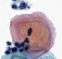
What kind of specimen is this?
Pap test, light microscopy.
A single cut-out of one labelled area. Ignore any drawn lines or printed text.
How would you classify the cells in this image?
The finding here is superficial squamous cell(s).